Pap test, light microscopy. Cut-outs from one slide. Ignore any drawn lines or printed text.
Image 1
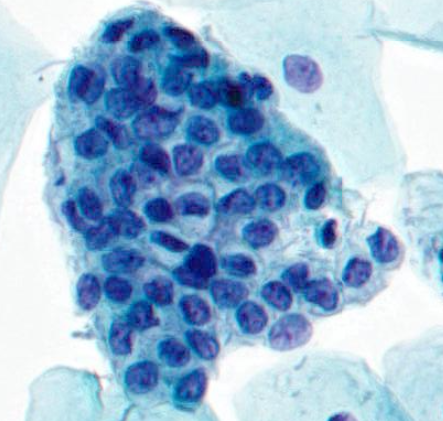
Endocervical glandular cell(s).
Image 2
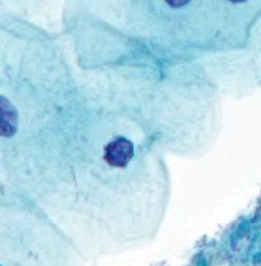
Superficial squamous cell(s). Category: normal cellular component.
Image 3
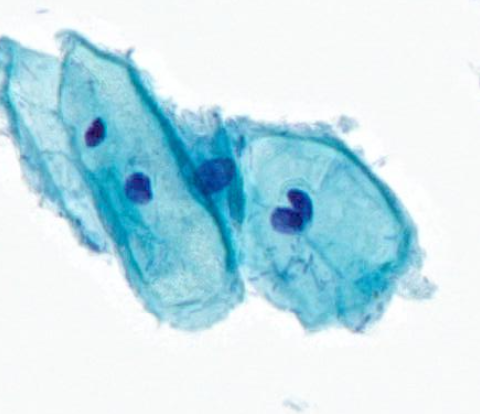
Seen here: superficial squamous cell(s) (category: normal cellular component).
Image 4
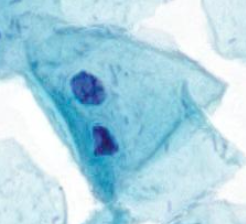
Superficial squamous cell(s).
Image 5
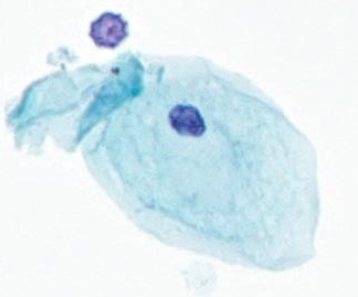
Superficial squamous cell(s). Category: normal cellular component.